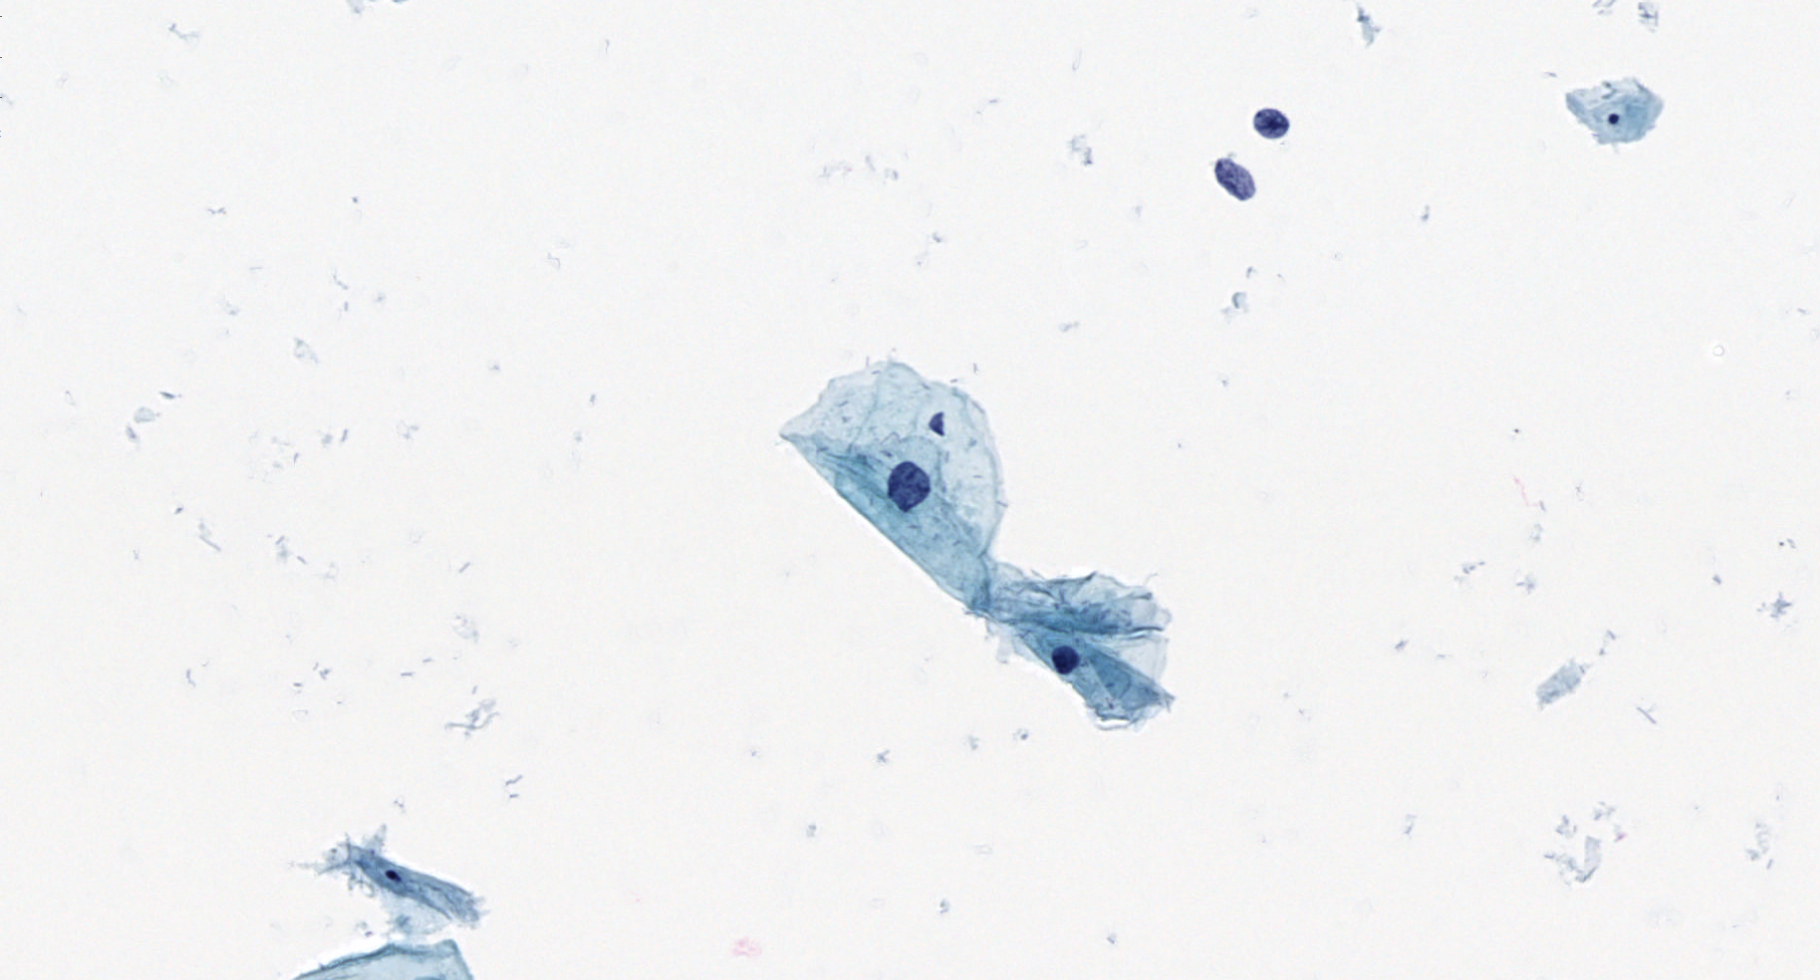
Papanicolaou-stained cervical cytology.
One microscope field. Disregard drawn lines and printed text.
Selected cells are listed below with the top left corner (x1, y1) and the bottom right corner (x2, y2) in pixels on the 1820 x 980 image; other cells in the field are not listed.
- x1=739, y1=295, x2=1051, y2=626: intermediate squamous cell(s)
- x1=1167, y1=138, x2=1319, y2=237: lymphocyte(s)
- x1=1184, y1=135, x2=1295, y2=221: lymphocyte(s)
- x1=1220, y1=80, x2=1319, y2=159: lymphocyte(s)
- x1=1233, y1=96, x2=1305, y2=151: lymphocyte(s)
- x1=1540, y1=48, x2=1718, y2=173: intermediate squamous cell(s)